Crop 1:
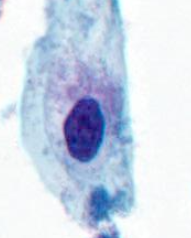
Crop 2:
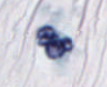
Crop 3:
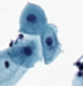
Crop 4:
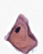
Papanicolaou-stained cervical cytology.
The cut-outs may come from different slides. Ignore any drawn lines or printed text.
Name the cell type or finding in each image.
Crop 1: LSIL
Crop 2: polymorphonuclear neutrophil(s)
Crop 3: squamous metaplasia
Crop 4: superficial squamous cell(s)